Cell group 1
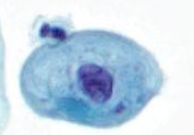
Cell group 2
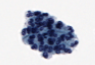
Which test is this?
Gynecologic cytology (Pap test).
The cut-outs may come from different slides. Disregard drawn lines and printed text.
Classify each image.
Cell group 1: squamous metaplasia
Cell group 2: polymorphonuclear neutrophil(s)